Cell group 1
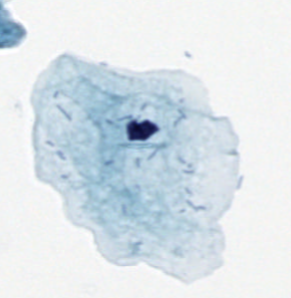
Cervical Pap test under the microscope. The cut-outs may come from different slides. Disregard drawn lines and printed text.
This shows superficial squamous cell(s).
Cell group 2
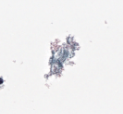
Read as fungal organisms morphologically consistent with Candida spp.
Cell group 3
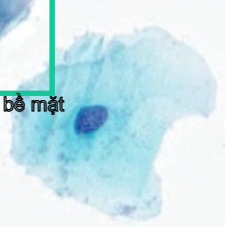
Intermediate squamous cell(s).
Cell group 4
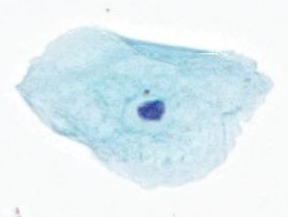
Read as intermediate squamous cell(s).
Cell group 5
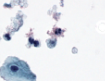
Trichomonas vaginalis.